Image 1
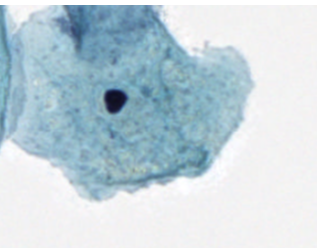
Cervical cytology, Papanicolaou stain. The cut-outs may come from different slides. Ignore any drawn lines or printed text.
Finding: superficial squamous cell(s)
Category: normal cellular component
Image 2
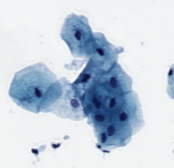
Finding: intermediate squamous cell(s)
Category: normal cellular component
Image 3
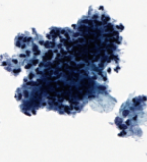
Finding: neutrophil(s)
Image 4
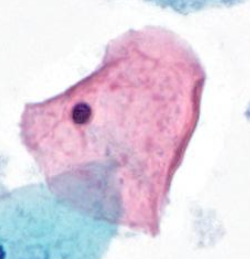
Finding: superficial squamous cell(s)
Category: normal cellular component
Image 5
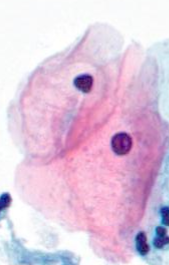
Finding: superficial squamous cell(s)
Category: normal cellular component